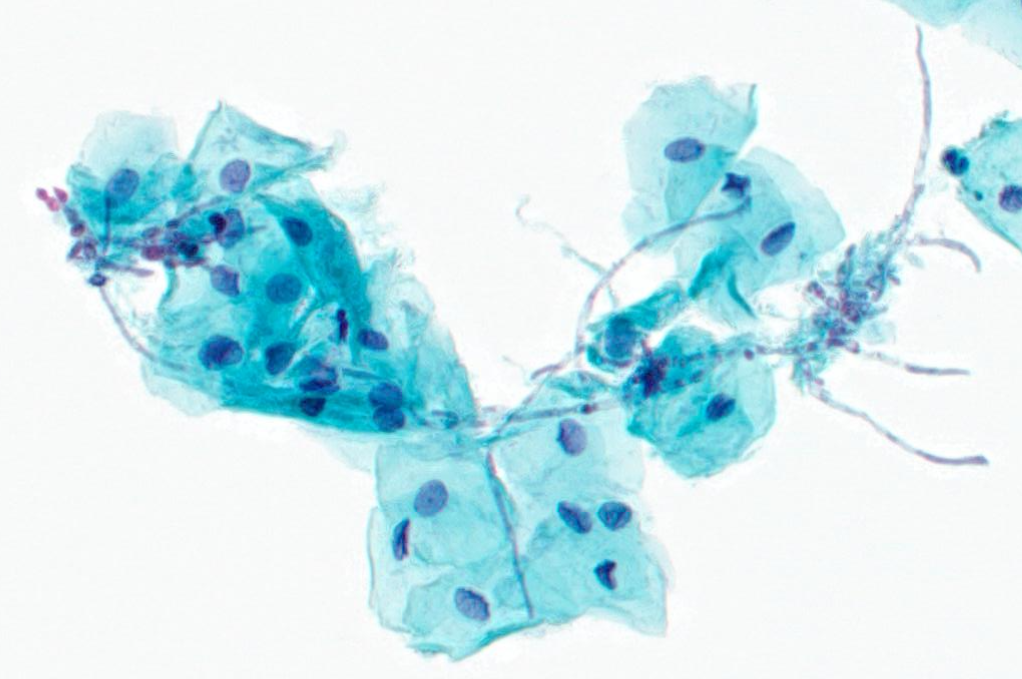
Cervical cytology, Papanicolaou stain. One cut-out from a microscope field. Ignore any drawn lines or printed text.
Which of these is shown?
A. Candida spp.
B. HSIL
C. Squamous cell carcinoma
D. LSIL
A. Candida spp.